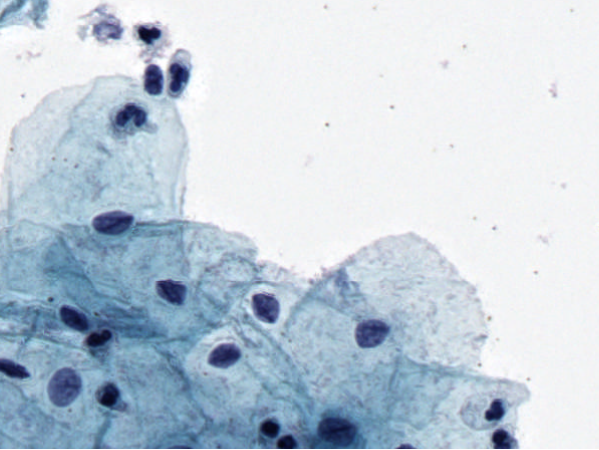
Gynecologic cytology (Pap test).
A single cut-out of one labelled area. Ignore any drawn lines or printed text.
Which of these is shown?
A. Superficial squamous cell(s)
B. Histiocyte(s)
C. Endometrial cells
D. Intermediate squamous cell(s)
D. Intermediate squamous cell(s)